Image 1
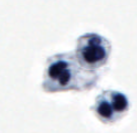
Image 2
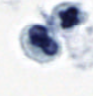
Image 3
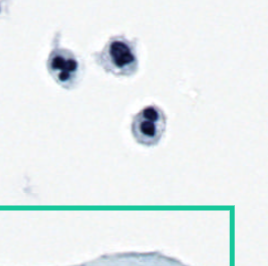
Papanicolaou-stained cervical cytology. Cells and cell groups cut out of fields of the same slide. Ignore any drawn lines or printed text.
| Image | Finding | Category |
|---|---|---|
| 1 | neutrophil(s) | - |
| 2 | neutrophil(s) | - |
| 3 | neutrophil(s) | - |